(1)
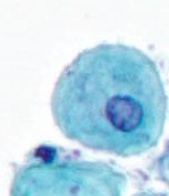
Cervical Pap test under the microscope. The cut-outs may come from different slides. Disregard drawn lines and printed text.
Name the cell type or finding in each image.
Interpretation: squamous metaplasia.
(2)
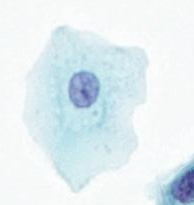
Read as intermediate squamous cell(s).
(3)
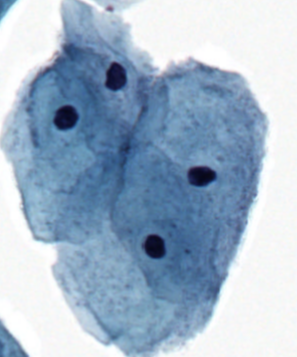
Seen here: superficial squamous cell(s) (category: normal cellular component).
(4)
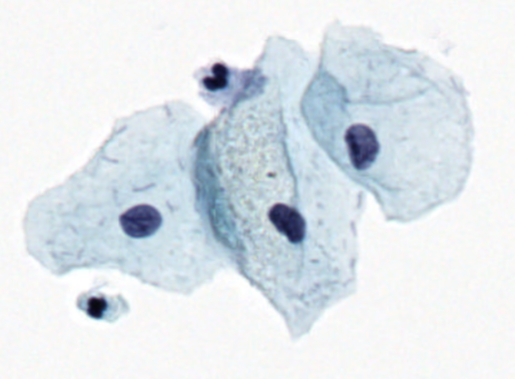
Seen here: intermediate squamous cell(s) (category: normal cellular component).